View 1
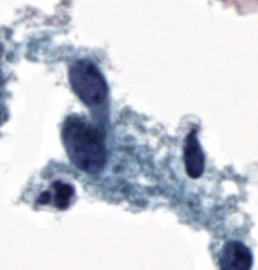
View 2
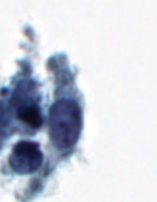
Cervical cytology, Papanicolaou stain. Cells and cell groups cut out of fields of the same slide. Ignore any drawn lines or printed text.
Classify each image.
View 1: endocervical glandular cell(s)
View 2: endocervical glandular cell(s)